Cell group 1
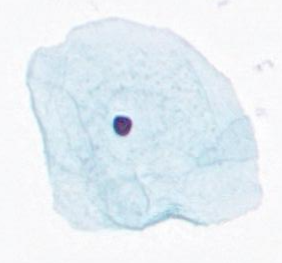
Pap test, light microscopy.
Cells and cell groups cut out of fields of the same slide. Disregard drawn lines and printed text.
The finding here is superficial squamous cell(s).
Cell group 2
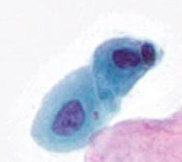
Squamous metaplasia. Category: non-neoplastic finding.
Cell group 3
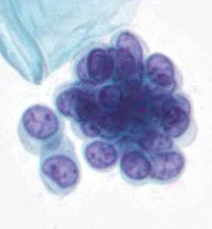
Endometrial cells.
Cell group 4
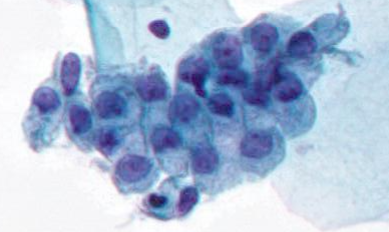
Endocervical cell(s).